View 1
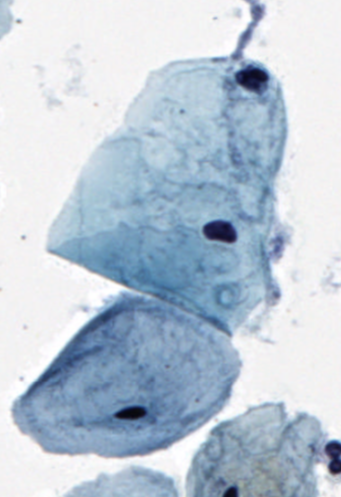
Pap test, light microscopy.
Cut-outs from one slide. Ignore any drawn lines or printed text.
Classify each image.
This shows superficial squamous cell(s).
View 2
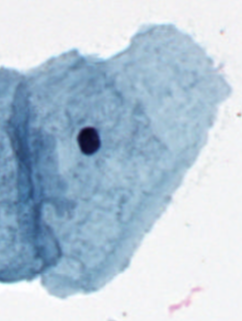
Seen here: superficial squamous cell(s) (category: normal cellular component).
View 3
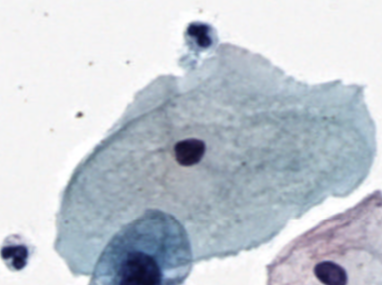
The finding here is superficial squamous cell(s).
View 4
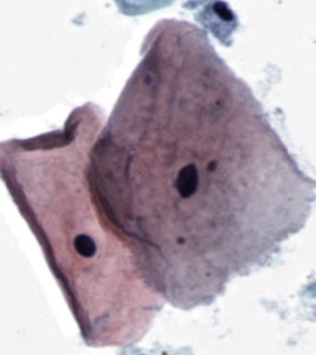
Seen here: superficial squamous cell(s) (category: normal cellular component).
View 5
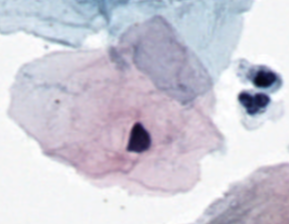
Superficial squamous cell(s).
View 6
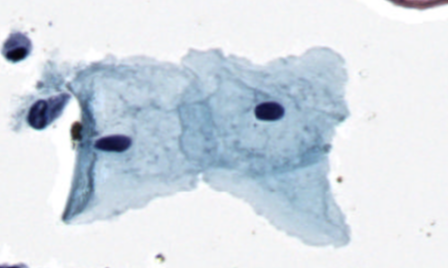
Interpretation: superficial squamous cell(s).